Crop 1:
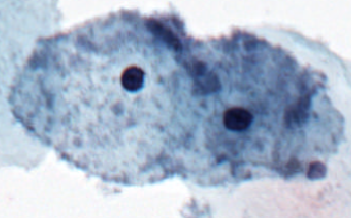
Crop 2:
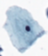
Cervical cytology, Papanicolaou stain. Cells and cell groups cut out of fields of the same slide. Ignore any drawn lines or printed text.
Crop 1: shift in flora suggestive of bacterial vaginosis
Crop 2: intermediate squamous cell(s)